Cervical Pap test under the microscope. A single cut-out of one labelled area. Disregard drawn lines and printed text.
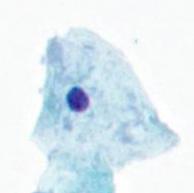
Intermediate squamous cell(s). Category: normal cellular component.